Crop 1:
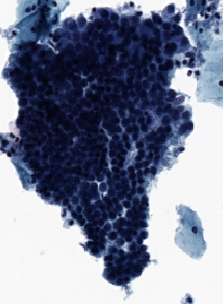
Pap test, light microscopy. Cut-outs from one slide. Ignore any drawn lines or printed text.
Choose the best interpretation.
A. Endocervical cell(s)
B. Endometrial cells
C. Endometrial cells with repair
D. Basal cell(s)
A. Endocervical cell(s)
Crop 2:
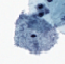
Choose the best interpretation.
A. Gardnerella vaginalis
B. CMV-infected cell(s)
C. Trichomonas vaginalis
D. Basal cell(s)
A. Gardnerella vaginalis